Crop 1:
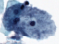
Cervical Pap test under the microscope.
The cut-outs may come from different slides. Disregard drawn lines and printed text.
Read as Gardnerella vaginalis.
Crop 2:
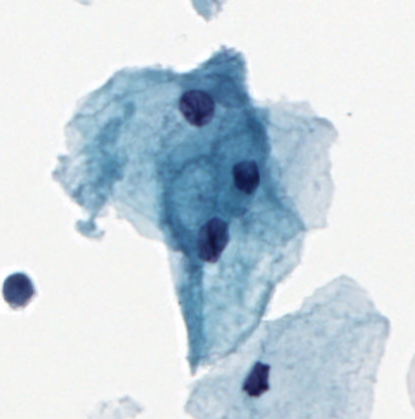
Seen here: intermediate squamous cell(s) (category: normal cellular component).
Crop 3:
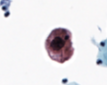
This shows LSIL.
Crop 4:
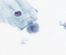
Seen here: Candida spp. (category: organism).
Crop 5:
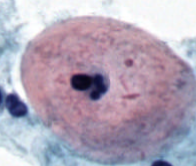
Interpretation: superficial squamous cell(s).